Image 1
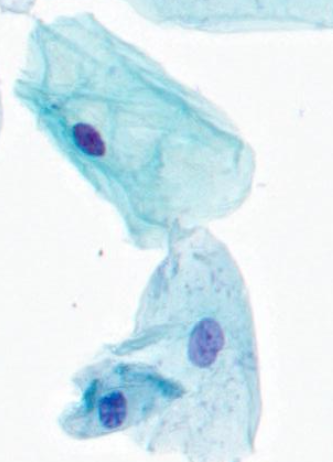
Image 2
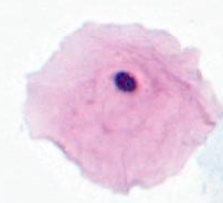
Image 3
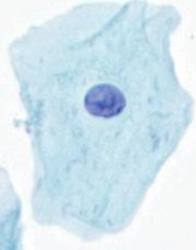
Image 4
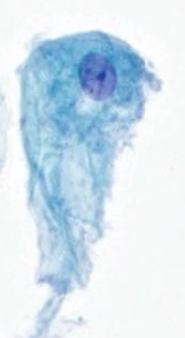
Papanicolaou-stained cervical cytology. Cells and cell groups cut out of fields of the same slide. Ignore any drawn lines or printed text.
Image 1: intermediate squamous cell(s)
Image 2: superficial squamous cell(s)
Image 3: intermediate squamous cell(s)
Image 4: intermediate squamous cell(s)